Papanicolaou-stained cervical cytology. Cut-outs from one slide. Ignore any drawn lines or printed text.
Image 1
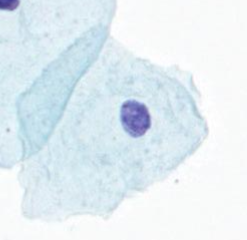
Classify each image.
The finding here is intermediate squamous cell(s).
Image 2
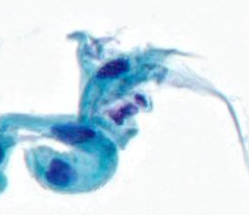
Squamous metaplasia.
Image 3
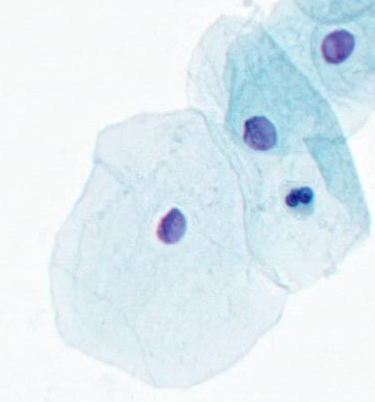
Seen here: intermediate squamous cell(s) (category: normal cellular component).
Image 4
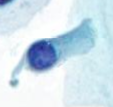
Read as endocervical cell(s).
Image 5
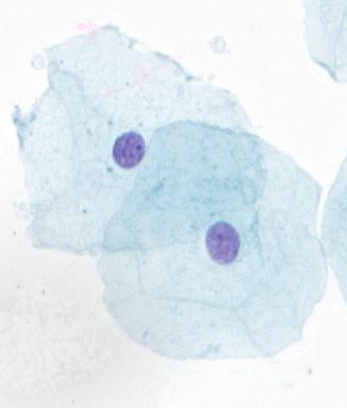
Intermediate squamous cell(s).